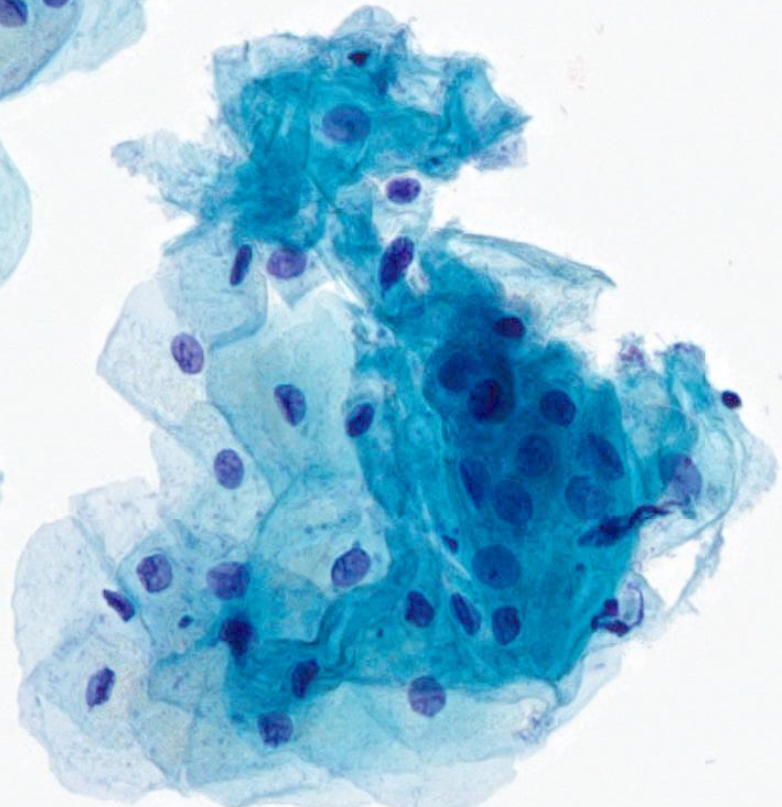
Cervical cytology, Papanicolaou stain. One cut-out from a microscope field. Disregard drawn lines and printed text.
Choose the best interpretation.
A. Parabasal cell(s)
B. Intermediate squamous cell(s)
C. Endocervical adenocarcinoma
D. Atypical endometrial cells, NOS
B. Intermediate squamous cell(s)